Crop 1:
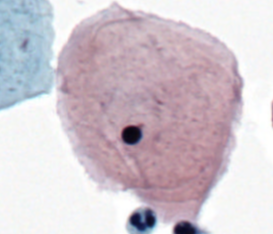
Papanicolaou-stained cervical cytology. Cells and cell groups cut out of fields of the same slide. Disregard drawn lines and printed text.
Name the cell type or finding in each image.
Interpretation: superficial squamous cell(s).
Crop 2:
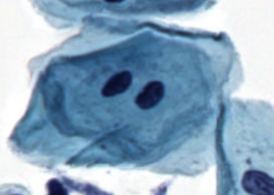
Intermediate squamous cell(s).
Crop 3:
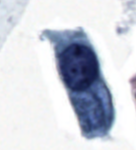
The finding here is endocervical glandular cell(s).